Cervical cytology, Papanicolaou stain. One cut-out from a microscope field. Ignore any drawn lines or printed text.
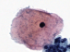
{"finding": "superficial squamous cell(s)", "category": "normal cellular component"}